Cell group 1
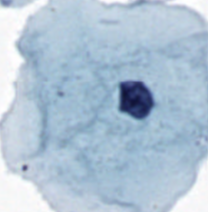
Cervical Pap test under the microscope.
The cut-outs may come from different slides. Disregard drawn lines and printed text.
{"finding": "intermediate squamous cell(s)", "category": "normal cellular component"}
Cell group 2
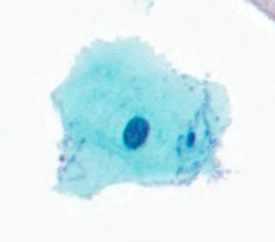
{"finding": "intermediate squamous cell(s)", "category": "normal cellular component"}
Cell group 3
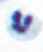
{"finding": "neutrophil(s)"}
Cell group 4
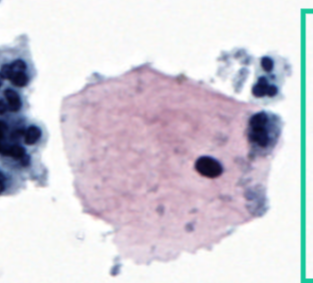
{"finding": "superficial squamous cell(s)", "category": "normal cellular component"}
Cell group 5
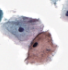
{"finding": "superficial squamous cell(s)", "category": "normal cellular component"}